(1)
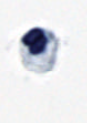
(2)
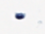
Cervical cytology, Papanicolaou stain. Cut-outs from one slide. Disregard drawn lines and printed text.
Image 1: polymorphonuclear neutrophil(s)
Image 2: polymorphonuclear neutrophil(s)